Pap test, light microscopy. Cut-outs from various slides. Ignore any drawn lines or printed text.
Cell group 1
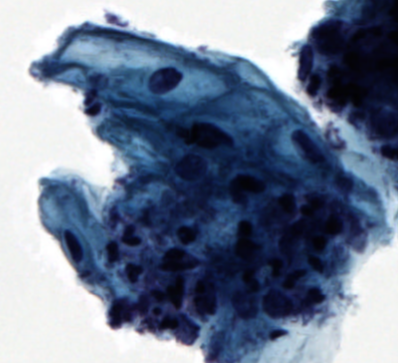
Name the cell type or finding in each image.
Squamous cell(s) with repair. Category: non-neoplastic finding.
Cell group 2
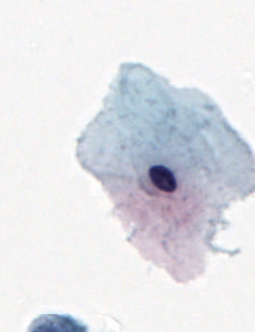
The finding here is Gardnerella vaginalis.
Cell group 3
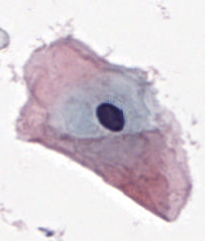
Superficial squamous cell(s). Category: normal cellular component.
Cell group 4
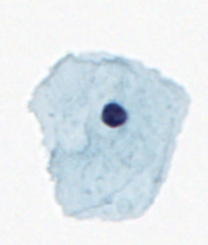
Read as intermediate squamous cell(s).
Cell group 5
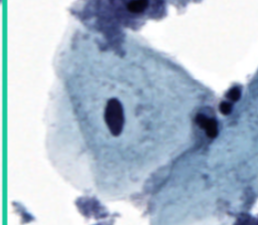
Superficial squamous cell(s).
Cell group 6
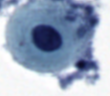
This shows parabasal cell(s).